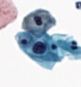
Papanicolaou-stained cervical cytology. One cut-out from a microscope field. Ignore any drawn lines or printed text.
LSIL. Category: epithelial cell abnormality, squamous.